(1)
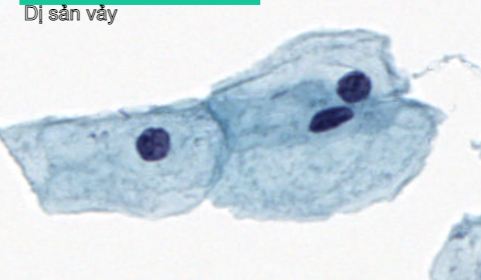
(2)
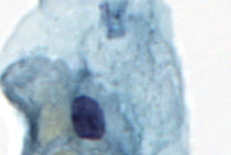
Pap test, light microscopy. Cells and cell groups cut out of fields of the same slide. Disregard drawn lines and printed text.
Image 1: intermediate squamous cell(s)
Image 2: intermediate squamous cell(s)